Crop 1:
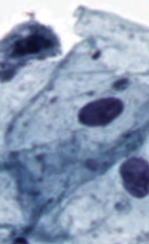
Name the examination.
Pap test, light microscopy.
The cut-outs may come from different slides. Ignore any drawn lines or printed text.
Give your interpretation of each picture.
The finding here is ASC-US.
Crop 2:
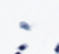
Seen here: Trichomonas vaginalis (category: organism).
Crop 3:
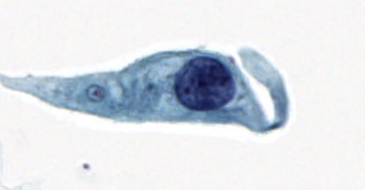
The finding here is squamous metaplasia.
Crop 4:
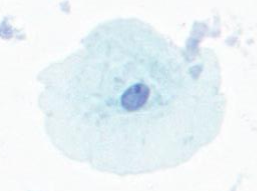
This shows intermediate squamous cell(s).
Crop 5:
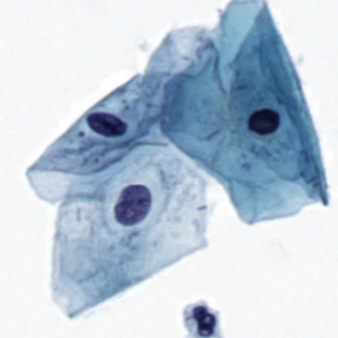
This shows intermediate squamous cell(s).
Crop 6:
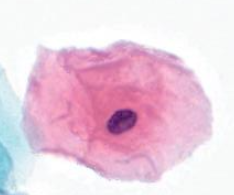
This shows superficial squamous cell(s).
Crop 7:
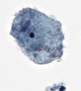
Interpretation: Gardnerella vaginalis.
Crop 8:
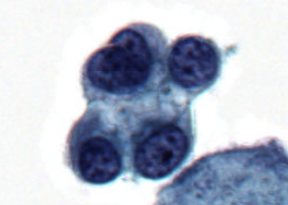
Seen here: atypical endocervical cells, favor neoplastic (category: epithelial cell abnormality, glandular).